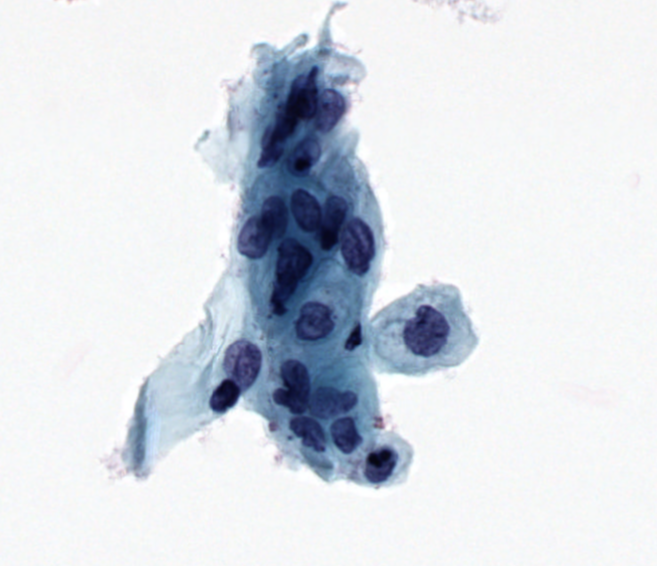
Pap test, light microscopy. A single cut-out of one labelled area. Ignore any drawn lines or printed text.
Finding: LSIL
Category: epithelial cell abnormality, squamous